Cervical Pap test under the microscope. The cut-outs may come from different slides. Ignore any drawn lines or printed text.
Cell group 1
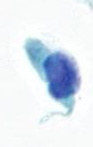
{"finding": "atypical glandular cells, NOS", "category": "epithelial cell abnormality, glandular"}
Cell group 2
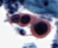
{"finding": "HSIL", "category": "epithelial cell abnormality, squamous"}
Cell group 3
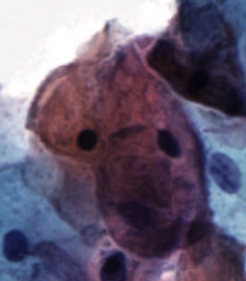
{"finding": "superficial squamous cell(s)", "category": "normal cellular component"}
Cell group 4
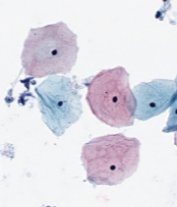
{"finding": "superficial squamous cell(s)", "category": "normal cellular component"}
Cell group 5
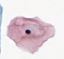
{"finding": "superficial squamous cell(s)", "category": "normal cellular component"}
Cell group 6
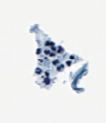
{"finding": "neutrophil(s)"}
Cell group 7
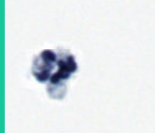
{"finding": "neutrophil(s)"}
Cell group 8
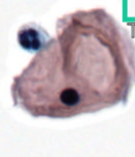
{"finding": "superficial squamous cell(s)", "category": "normal cellular component"}